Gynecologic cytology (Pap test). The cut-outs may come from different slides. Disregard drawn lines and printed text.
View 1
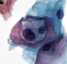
{"finding": "LSIL", "category": "epithelial cell abnormality, squamous"}
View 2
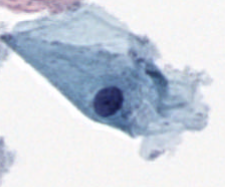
{"finding": "intermediate squamous cell(s)", "category": "normal cellular component"}
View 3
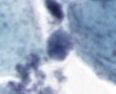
{"finding": "Trichomonas vaginalis", "category": "organism"}
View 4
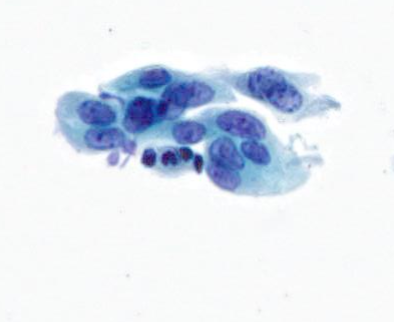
{"finding": "endocervical cell(s)", "category": "normal cellular component"}
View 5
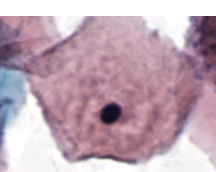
{"finding": "superficial squamous cell(s)", "category": "normal cellular component"}
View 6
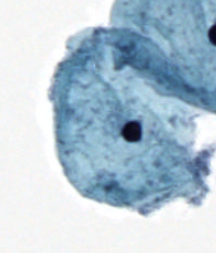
{"finding": "superficial squamous cell(s)", "category": "normal cellular component"}
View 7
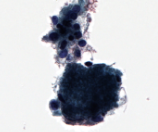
{"finding": "HSIL", "category": "epithelial cell abnormality, squamous"}
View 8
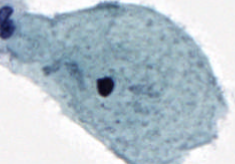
{"finding": "superficial squamous cell(s)", "category": "normal cellular component"}